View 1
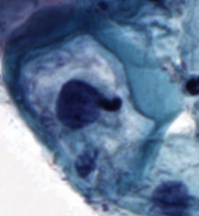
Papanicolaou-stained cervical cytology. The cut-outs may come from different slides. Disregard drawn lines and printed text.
Interpretation: LSIL.
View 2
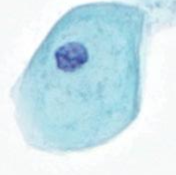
Interpretation: intermediate squamous cell(s).
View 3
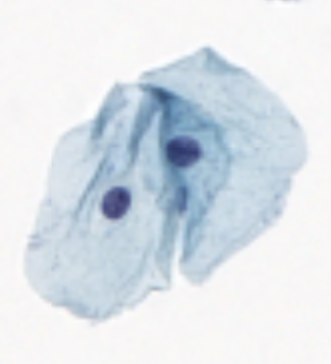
Interpretation: intermediate squamous cell(s).
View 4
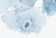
Squamous cell(s) with a perinuclear halo.
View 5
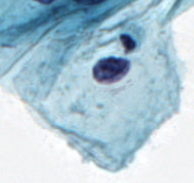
This shows intermediate squamous cell(s).
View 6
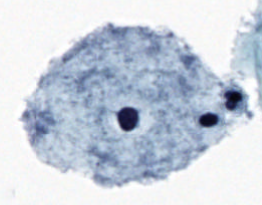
The finding here is shift in flora suggestive of bacterial vaginosis.